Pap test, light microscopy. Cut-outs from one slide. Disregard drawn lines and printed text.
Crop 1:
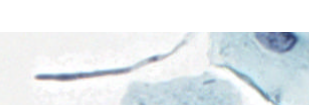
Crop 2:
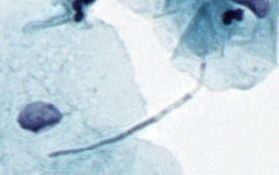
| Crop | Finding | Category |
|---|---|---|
| 1 | Candida spp. | organism |
| 2 | Candida spp. | organism |